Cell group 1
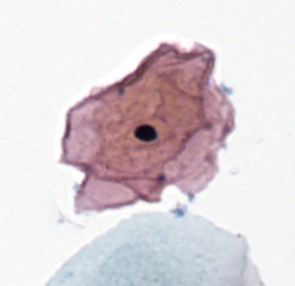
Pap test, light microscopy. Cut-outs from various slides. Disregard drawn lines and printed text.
Finding: superficial squamous cell(s)
Category: normal cellular component
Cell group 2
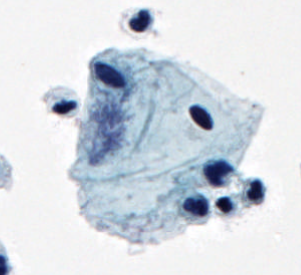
Finding: intermediate squamous cell(s)
Category: normal cellular component
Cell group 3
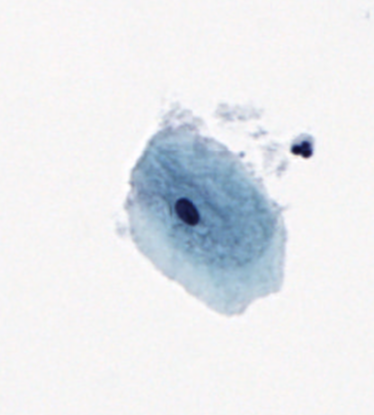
Finding: superficial squamous cell(s)
Category: normal cellular component
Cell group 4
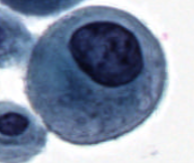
Finding: ASC-H
Category: epithelial cell abnormality, squamous
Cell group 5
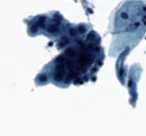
Finding: squamous metaplasia
Category: non-neoplastic finding
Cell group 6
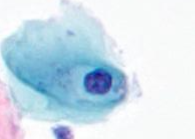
Finding: atypical squamous cells of undetermined significance (ASC-US)
Category: epithelial cell abnormality, squamous